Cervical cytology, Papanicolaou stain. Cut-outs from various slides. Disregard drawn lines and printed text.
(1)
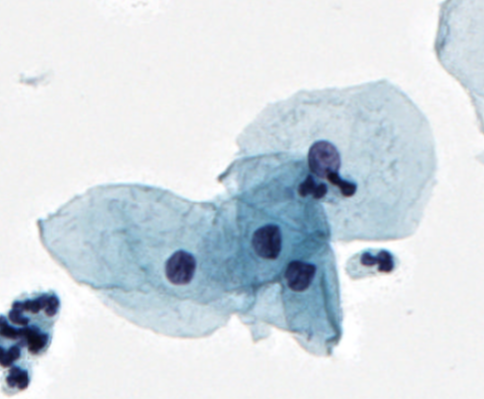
Seen here: intermediate squamous cell(s) (category: normal cellular component).
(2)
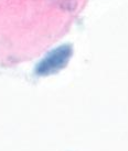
Trichomonas vaginalis. Category: organism.
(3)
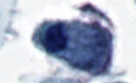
Read as endocervical glandular cell(s).
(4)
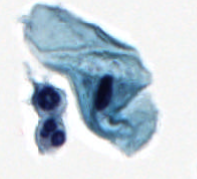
This shows intermediate squamous cell(s).